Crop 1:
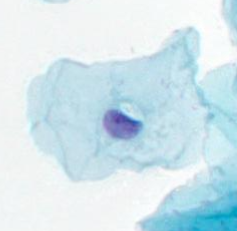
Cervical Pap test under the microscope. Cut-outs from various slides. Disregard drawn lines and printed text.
This shows intermediate squamous cell(s).
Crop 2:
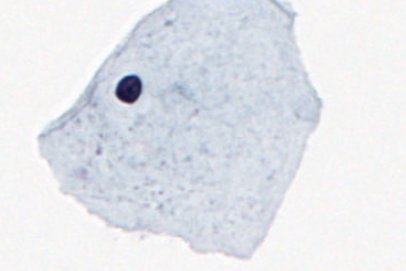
Read as superficial squamous cell(s).
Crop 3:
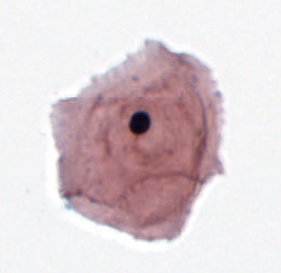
This shows superficial squamous cell(s).
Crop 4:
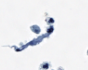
Trichomonas vaginalis. Category: organism.
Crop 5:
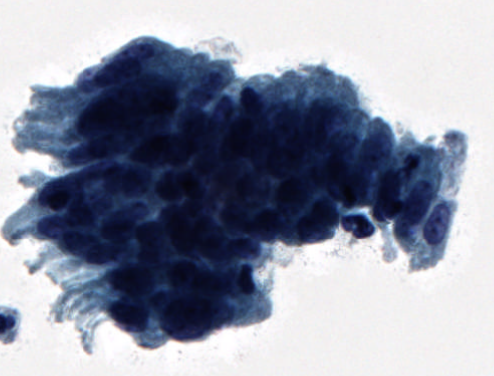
Read as endocervical cell(s).
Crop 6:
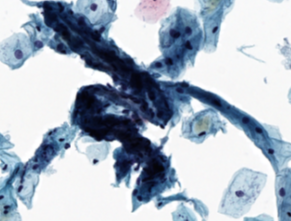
Seen here: squamous cell(s) with repair (category: non-neoplastic finding).
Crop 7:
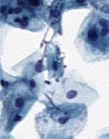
This shows fungal organisms morphologically consistent with Candida spp.
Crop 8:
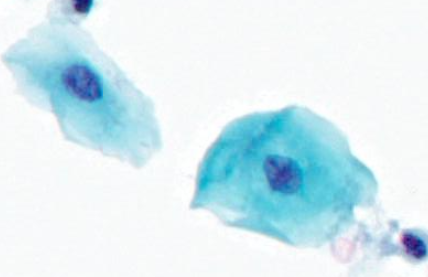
Read as intermediate squamous cell(s).